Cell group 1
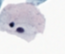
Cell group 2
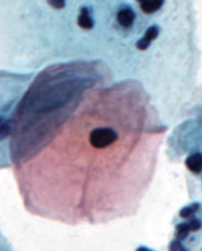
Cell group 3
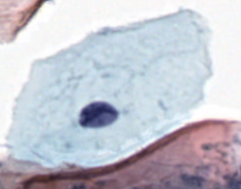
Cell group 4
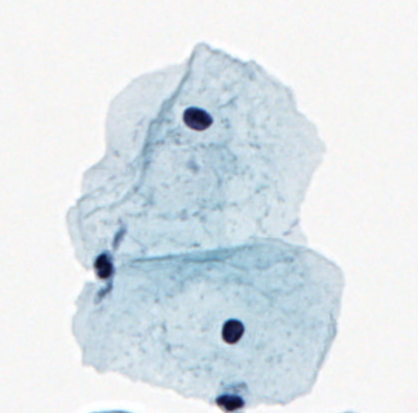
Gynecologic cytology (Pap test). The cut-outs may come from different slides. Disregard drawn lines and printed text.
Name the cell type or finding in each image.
Cell group 1: superficial squamous cell(s)
Cell group 2: superficial squamous cell(s)
Cell group 3: intermediate squamous cell(s)
Cell group 4: superficial squamous cell(s)